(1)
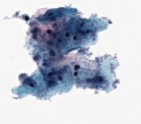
Gynecologic cytology (Pap test).
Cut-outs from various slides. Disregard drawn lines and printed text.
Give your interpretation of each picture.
Read as Gardnerella vaginalis (shift in flora suggestive of bacterial vaginosis).
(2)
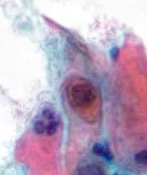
The finding here is squamous cell carcinoma (SCC).
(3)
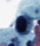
Interpretation: HSIL.
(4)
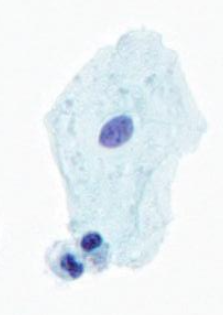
Intermediate squamous cell(s).
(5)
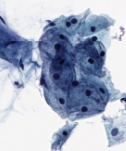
Gardnerella vaginalis (shift in flora suggestive of bacterial vaginosis).